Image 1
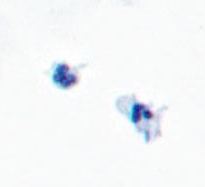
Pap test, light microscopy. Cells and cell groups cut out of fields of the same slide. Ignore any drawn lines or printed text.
Interpretation: polymorphonuclear neutrophil(s).
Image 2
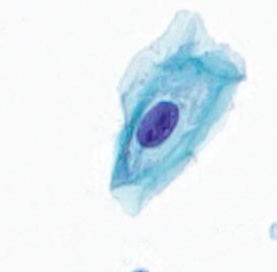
ASC-US. Category: epithelial cell abnormality, squamous.
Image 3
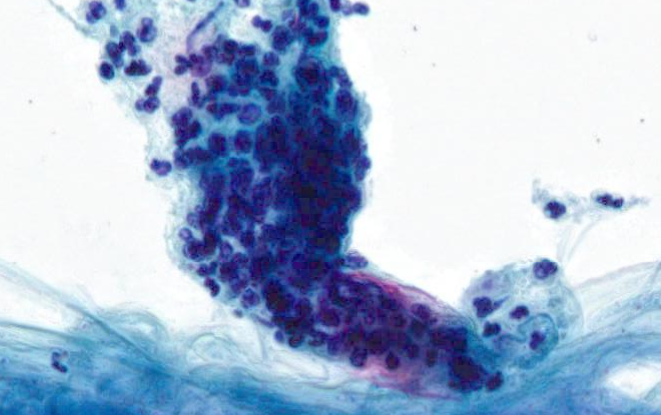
Read as polymorphonuclear neutrophil(s).
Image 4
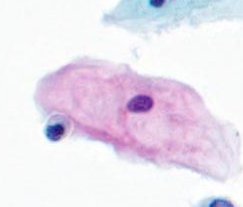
The finding here is superficial squamous cell(s).